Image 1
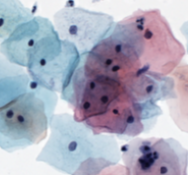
Gynecologic cytology (Pap test).
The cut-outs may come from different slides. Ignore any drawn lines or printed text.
The finding here is superficial squamous cell(s).
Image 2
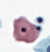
Interpretation: superficial squamous cell(s).